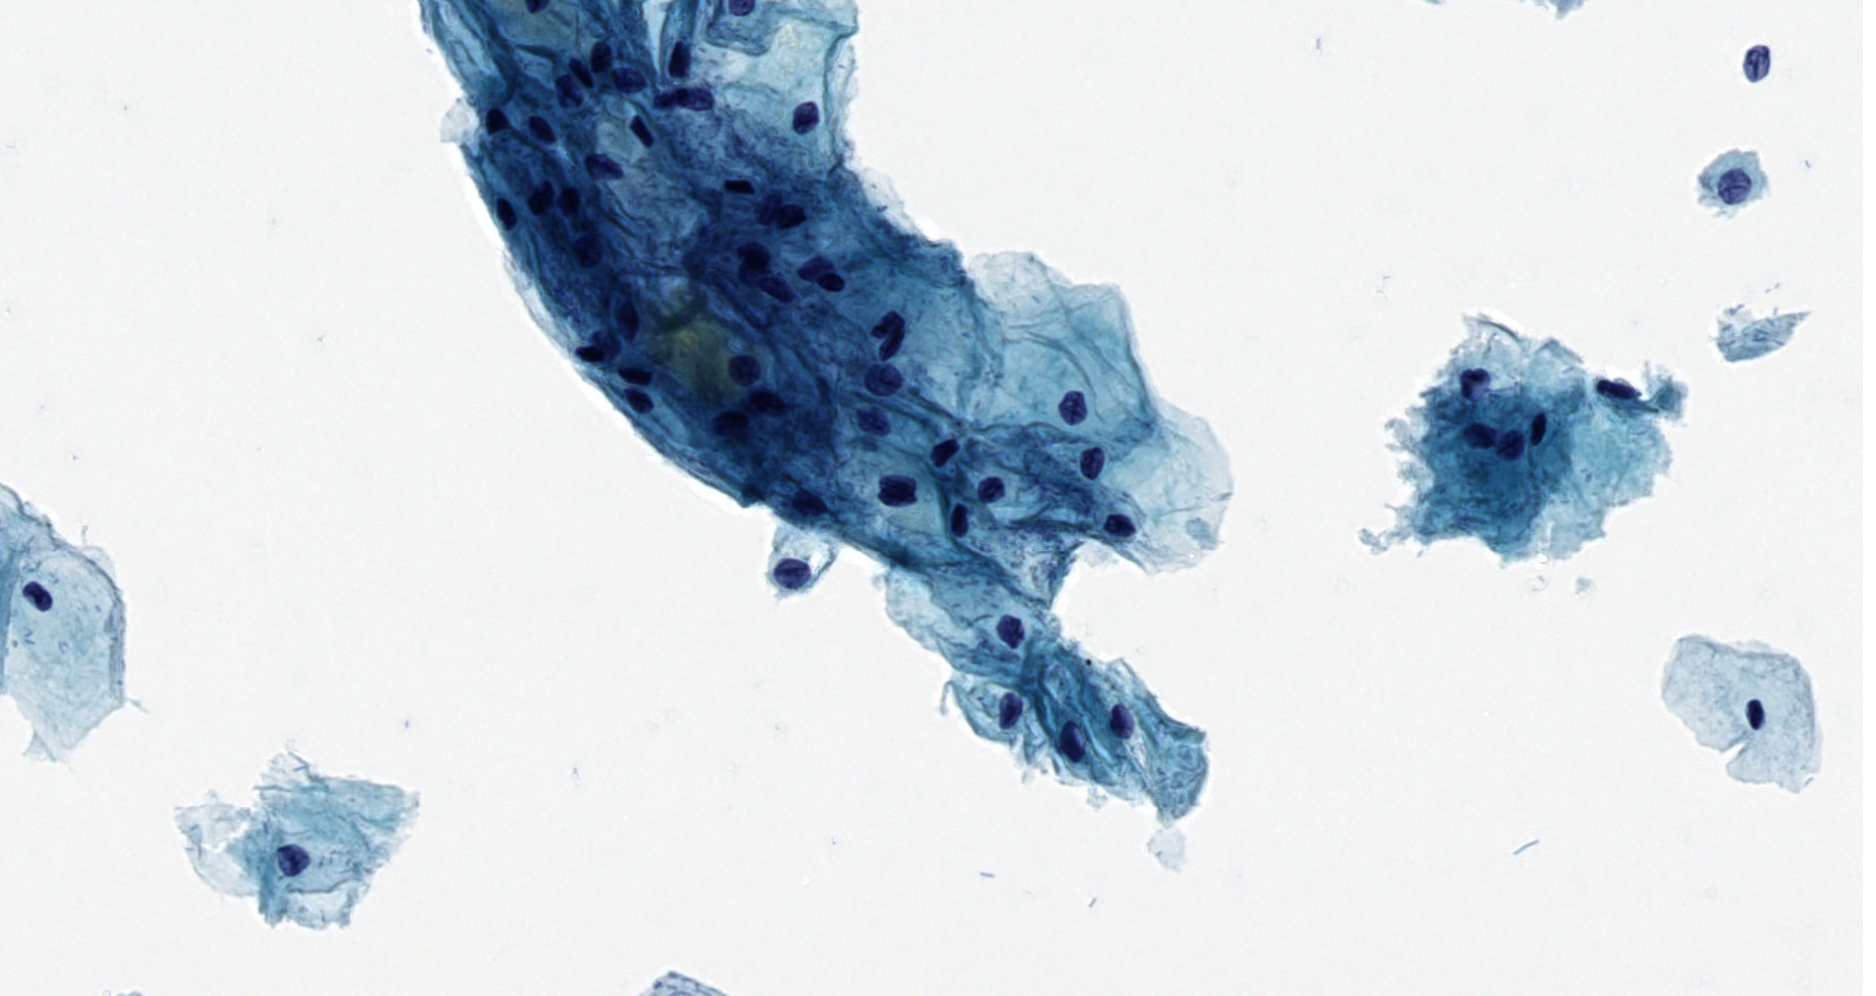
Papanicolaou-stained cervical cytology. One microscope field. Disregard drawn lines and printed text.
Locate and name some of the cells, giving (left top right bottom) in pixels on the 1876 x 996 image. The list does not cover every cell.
- (874 560 1277 841): intermediate squamous cell(s)
- (1647 591 1845 843): superficial squamous cell(s)